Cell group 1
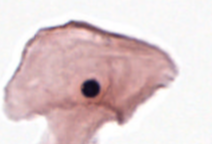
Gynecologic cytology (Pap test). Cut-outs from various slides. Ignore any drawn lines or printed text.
{"finding": "superficial squamous cell(s)", "category": "normal cellular component"}
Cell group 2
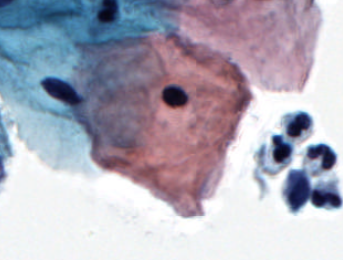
{"finding": "superficial squamous cell(s)", "category": "normal cellular component"}
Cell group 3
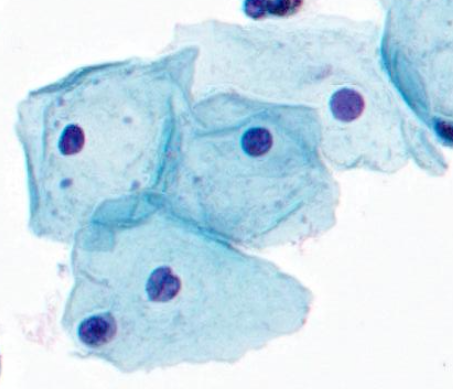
{"finding": "intermediate squamous cell(s)", "category": "normal cellular component"}
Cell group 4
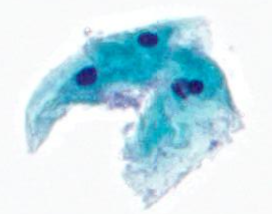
{"finding": "superficial squamous cell(s)", "category": "normal cellular component"}
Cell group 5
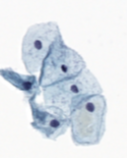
{"finding": "intermediate squamous cell(s)", "category": "normal cellular component"}
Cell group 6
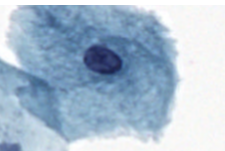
{"finding": "intermediate squamous cell(s)", "category": "normal cellular component"}